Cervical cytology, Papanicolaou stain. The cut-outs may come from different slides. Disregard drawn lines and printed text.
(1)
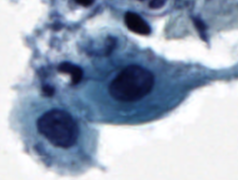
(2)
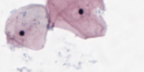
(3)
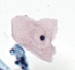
Image 1: parabasal cell(s)
Image 2: superficial squamous cell(s)
Image 3: superficial squamous cell(s)